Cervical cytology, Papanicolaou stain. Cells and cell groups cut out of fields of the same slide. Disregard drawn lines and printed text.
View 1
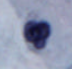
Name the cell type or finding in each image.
The finding here is polymorphonuclear neutrophil(s).
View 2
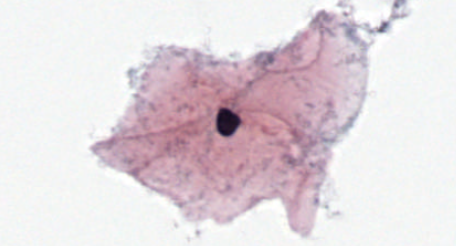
Superficial squamous cell(s). Category: normal cellular component.